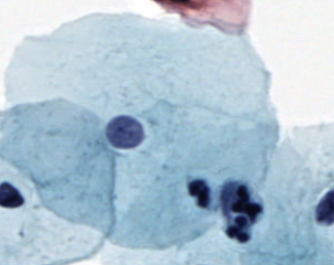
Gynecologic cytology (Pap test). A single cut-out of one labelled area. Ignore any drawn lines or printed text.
Finding: intermediate squamous cell(s)
Category: normal cellular component